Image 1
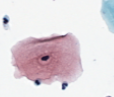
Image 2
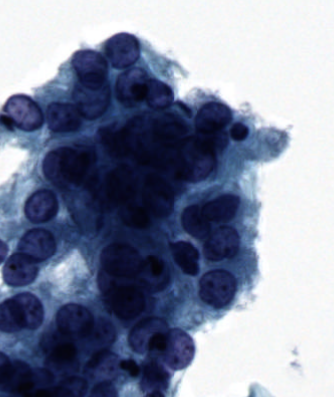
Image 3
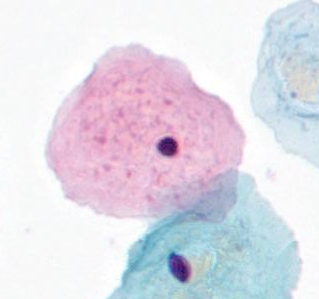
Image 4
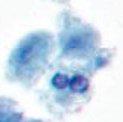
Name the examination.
Cervical Pap test under the microscope.
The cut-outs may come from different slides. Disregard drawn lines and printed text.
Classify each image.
Image 1: superficial squamous cell(s)
Image 2: ASC-H
Image 3: superficial squamous cell(s)
Image 4: Trichomonas vaginalis